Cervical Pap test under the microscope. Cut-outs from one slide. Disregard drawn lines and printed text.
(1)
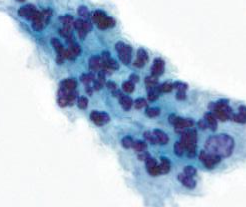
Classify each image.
Interpretation: polymorphonuclear neutrophil(s).
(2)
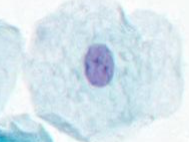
Read as intermediate squamous cell(s).
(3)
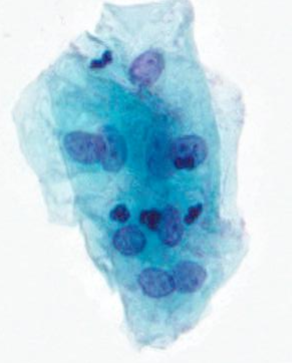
The finding here is intermediate squamous cell(s).
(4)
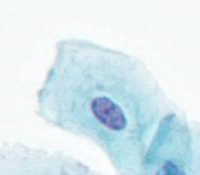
Read as intermediate squamous cell(s).
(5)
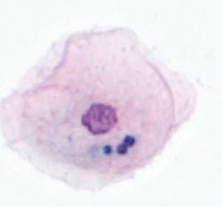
Keratotic change.